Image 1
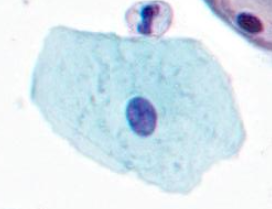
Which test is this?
Cervical Pap test under the microscope.
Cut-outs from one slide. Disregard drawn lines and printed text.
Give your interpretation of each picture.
This shows intermediate squamous cell(s).
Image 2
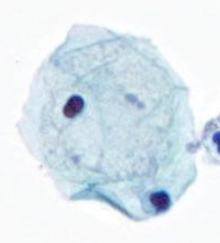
Seen here: superficial squamous cell(s) (category: normal cellular component).
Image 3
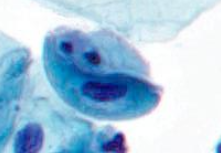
Interpretation: atypical squamous cells of undetermined significance (ASC-US).
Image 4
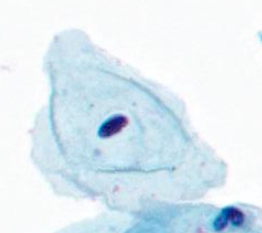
This shows superficial squamous cell(s).
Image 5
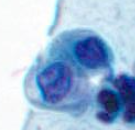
High-grade squamous intraepithelial lesion (HSIL).
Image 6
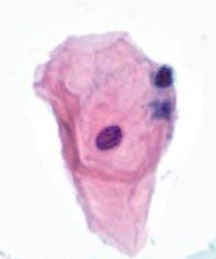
Interpretation: superficial squamous cell(s).
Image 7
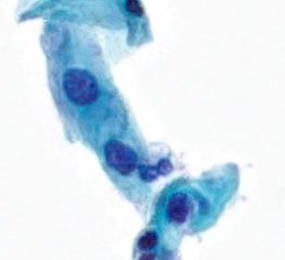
Interpretation: squamous metaplasia.
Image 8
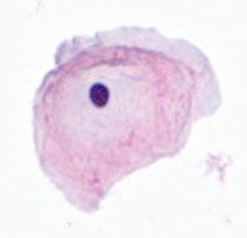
Read as superficial squamous cell(s).